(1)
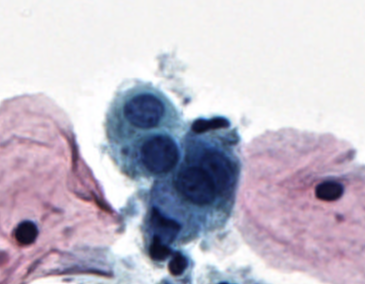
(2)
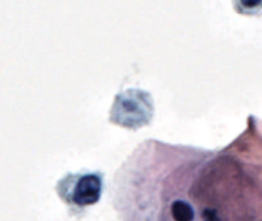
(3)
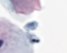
Cervical Pap test under the microscope.
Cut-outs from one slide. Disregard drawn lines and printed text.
{"image_1": "endocervical cell(s)", "image_2": "Trichomonas vaginalis", "image_3": "Trichomonas vaginalis"}